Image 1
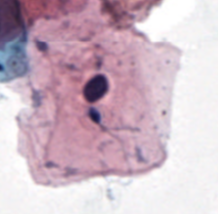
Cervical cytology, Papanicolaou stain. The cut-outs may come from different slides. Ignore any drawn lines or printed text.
Interpretation: superficial squamous cell(s).
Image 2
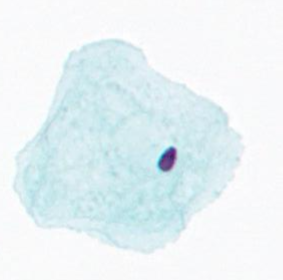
Seen here: superficial squamous cell(s) (category: normal cellular component).
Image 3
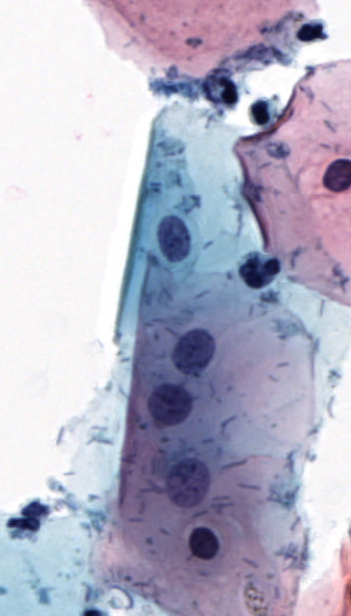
Interpretation: intermediate squamous cell(s).
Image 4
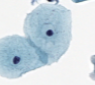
Seen here: intermediate squamous cell(s) (category: normal cellular component).
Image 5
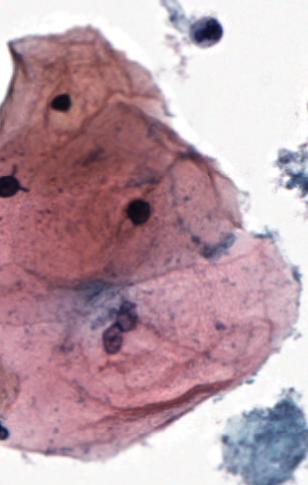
Read as superficial squamous cell(s).